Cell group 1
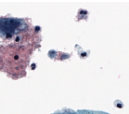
Cervical Pap test under the microscope.
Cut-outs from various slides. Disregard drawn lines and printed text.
Finding: Trichomonas vaginalis
Category: organism
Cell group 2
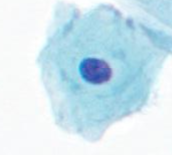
Finding: intermediate squamous cell(s)
Category: normal cellular component
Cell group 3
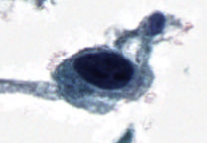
Finding: high-grade squamous intraepithelial lesion (HSIL)
Category: epithelial cell abnormality, squamous
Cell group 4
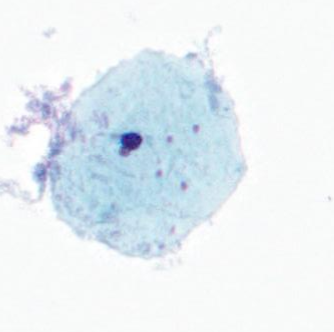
Finding: superficial squamous cell(s)
Category: normal cellular component
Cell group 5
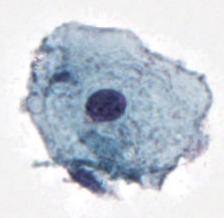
Finding: intermediate squamous cell(s)
Category: normal cellular component
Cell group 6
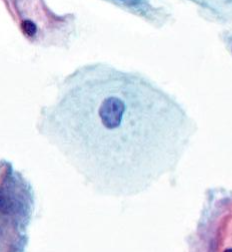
Finding: intermediate squamous cell(s)
Category: normal cellular component
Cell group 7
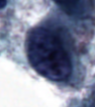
Finding: atypical glandular cells, NOS
Category: epithelial cell abnormality, glandular
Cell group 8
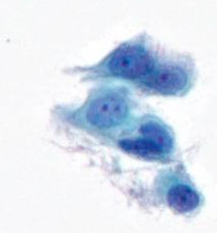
Finding: high-grade squamous intraepithelial lesion (HSIL)
Category: epithelial cell abnormality, squamous